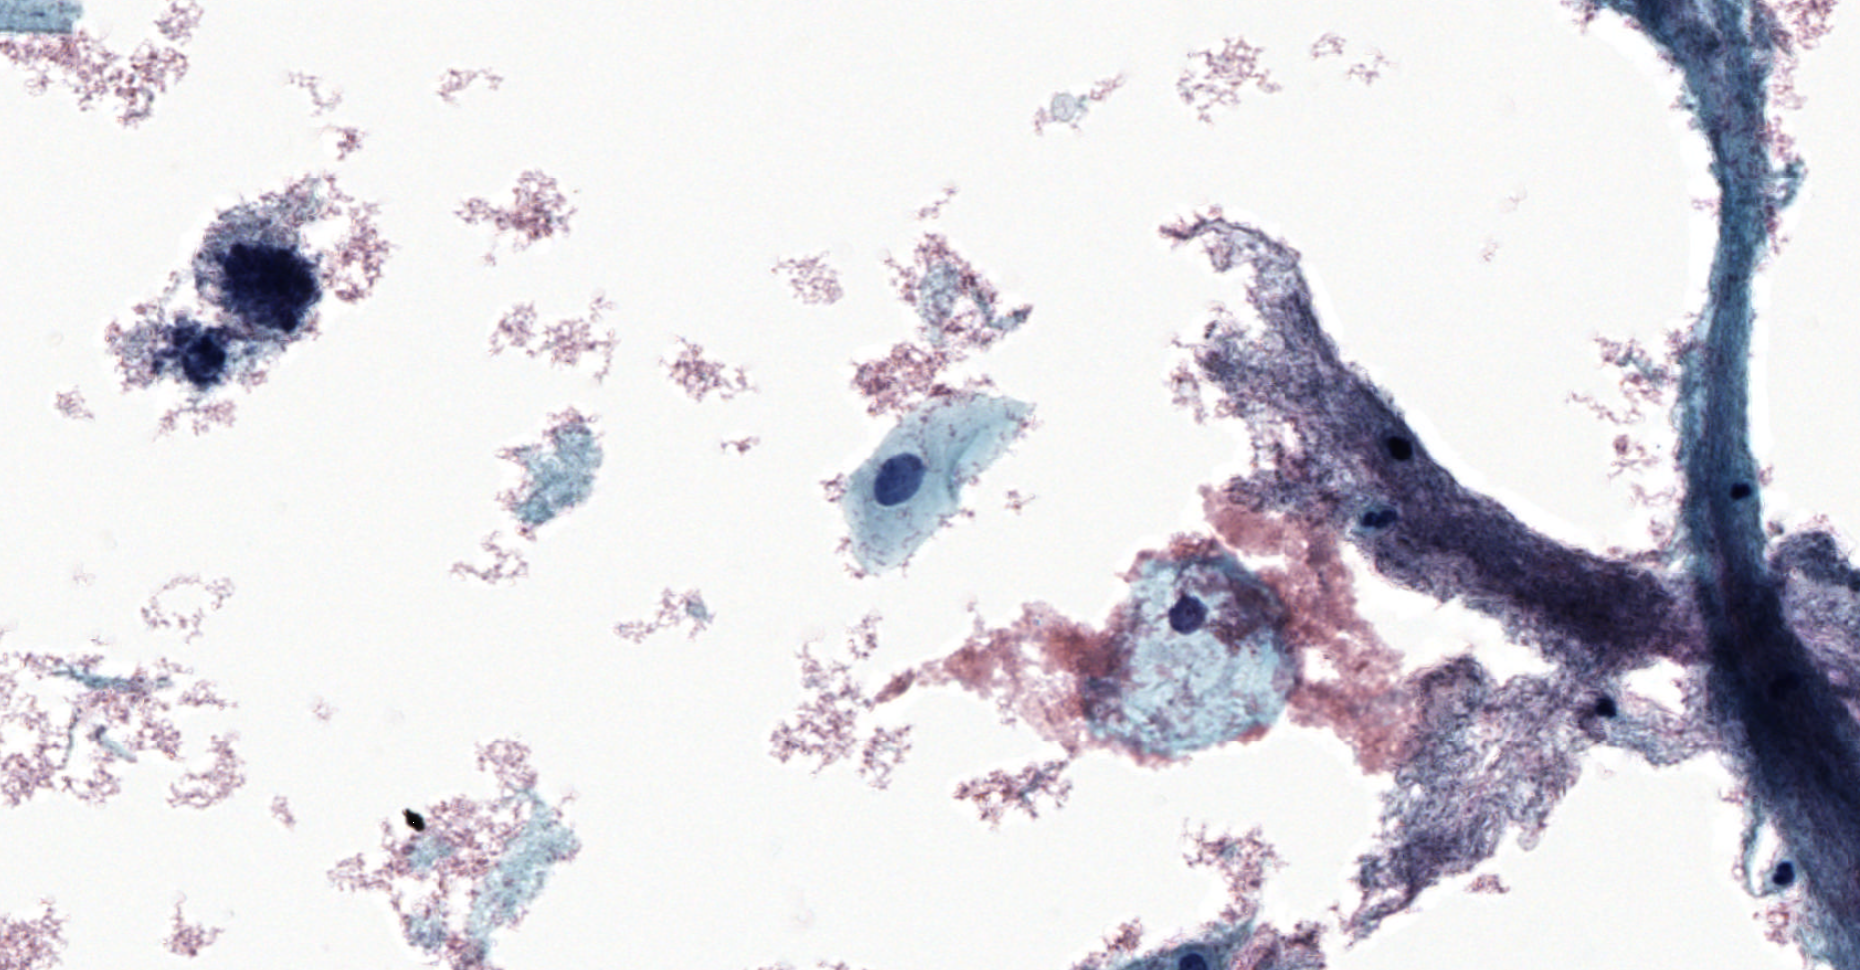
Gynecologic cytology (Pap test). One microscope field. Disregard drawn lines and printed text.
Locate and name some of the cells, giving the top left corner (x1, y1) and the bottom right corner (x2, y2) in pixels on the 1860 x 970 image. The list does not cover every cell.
1. Intermediate squamous cell(s): x1=804, y1=305, x2=1042, y2=600
2. Intermediate squamous cell(s): x1=1064, y1=519, x2=1368, y2=801